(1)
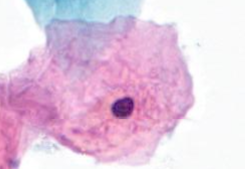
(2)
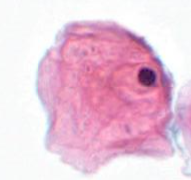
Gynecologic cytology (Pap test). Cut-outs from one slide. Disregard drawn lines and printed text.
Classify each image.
Image 1: superficial squamous cell(s)
Image 2: superficial squamous cell(s)